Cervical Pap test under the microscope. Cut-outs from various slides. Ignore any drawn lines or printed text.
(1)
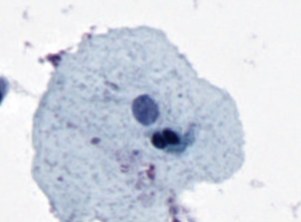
The finding here is intermediate squamous cell(s).
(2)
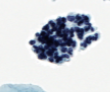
Interpretation: polymorphonuclear neutrophil(s).
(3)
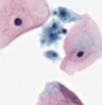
Interpretation: Trichomonas vaginalis.
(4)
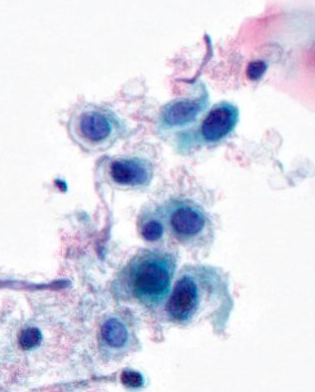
HSIL. Category: epithelial cell abnormality, squamous.
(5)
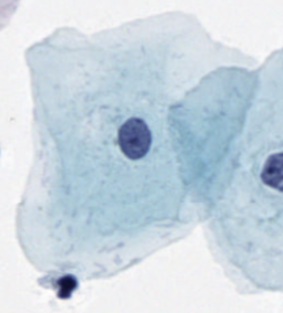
Interpretation: intermediate squamous cell(s).
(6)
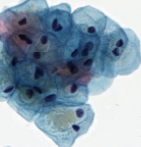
Atypical squamous cells, cannot exclude HSIL (ASC-H). Category: epithelial cell abnormality, squamous.
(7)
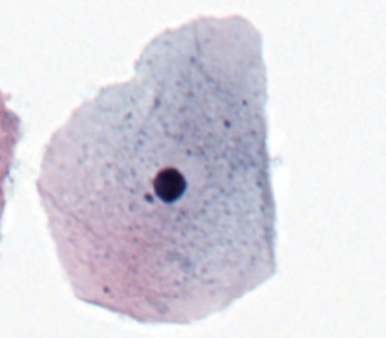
Read as superficial squamous cell(s).
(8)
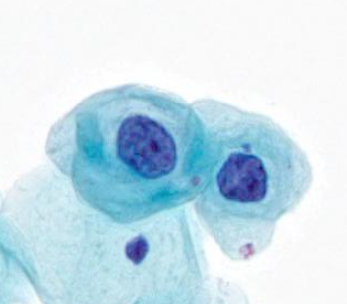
Low-grade squamous intraepithelial lesion (LSIL). Category: epithelial cell abnormality, squamous.